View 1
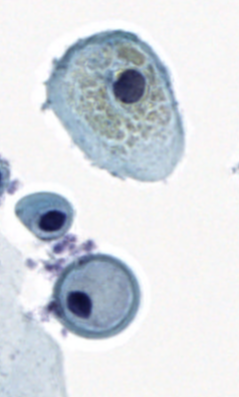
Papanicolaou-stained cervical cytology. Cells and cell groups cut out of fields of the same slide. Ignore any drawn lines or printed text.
Finding: parabasal cell(s)
Category: normal cellular component
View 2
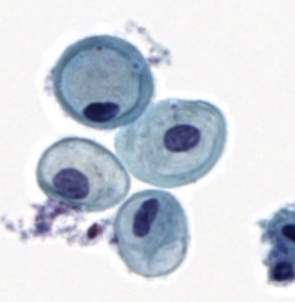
Finding: parabasal cell(s)
Category: normal cellular component
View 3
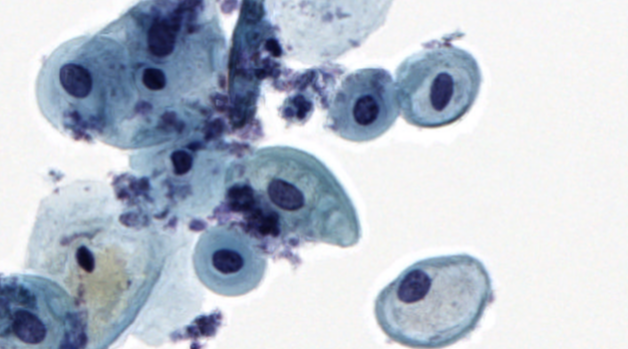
Finding: parabasal cell(s)
Category: normal cellular component
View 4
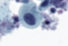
Finding: atypical squamous cells, cannot exclude HSIL (ASC-H)
Category: epithelial cell abnormality, squamous
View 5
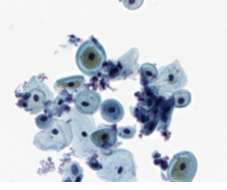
Finding: parabasal cell(s)
Category: normal cellular component
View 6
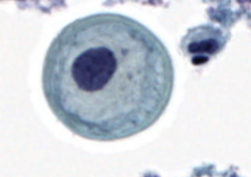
Finding: parabasal cell(s)
Category: normal cellular component